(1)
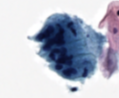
Cervical cytology, Papanicolaou stain.
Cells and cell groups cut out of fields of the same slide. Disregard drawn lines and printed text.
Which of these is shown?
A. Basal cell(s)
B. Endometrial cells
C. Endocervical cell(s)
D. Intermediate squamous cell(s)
C. Endocervical cell(s)
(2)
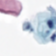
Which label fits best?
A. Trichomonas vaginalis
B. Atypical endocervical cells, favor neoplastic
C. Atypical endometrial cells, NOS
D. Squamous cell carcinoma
A. Trichomonas vaginalis
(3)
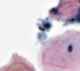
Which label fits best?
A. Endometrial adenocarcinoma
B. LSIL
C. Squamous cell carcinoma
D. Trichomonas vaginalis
D. Trichomonas vaginalis